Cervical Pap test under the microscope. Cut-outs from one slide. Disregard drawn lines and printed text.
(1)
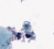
{"finding": "Trichomonas vaginalis", "category": "organism"}
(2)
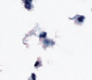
{"finding": "Trichomonas vaginalis", "category": "organism"}
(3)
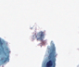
{"finding": "Trichomonas vaginalis", "category": "organism"}